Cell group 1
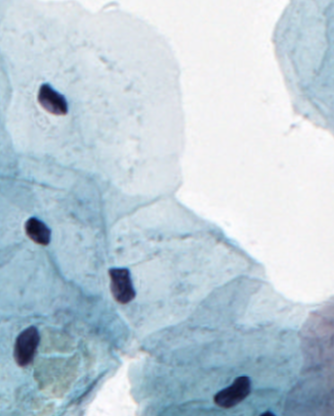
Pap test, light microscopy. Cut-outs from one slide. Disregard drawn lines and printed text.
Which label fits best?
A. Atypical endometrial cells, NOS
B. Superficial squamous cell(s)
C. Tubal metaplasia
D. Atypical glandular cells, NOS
B. Superficial squamous cell(s)
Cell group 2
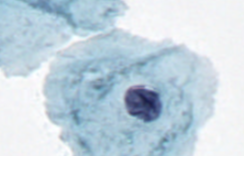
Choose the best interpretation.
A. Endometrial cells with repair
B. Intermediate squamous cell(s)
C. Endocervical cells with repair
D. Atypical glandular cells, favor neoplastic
B. Intermediate squamous cell(s)
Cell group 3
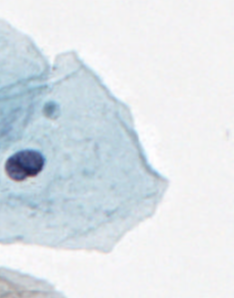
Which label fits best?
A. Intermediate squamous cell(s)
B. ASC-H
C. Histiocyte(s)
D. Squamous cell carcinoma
A. Intermediate squamous cell(s)